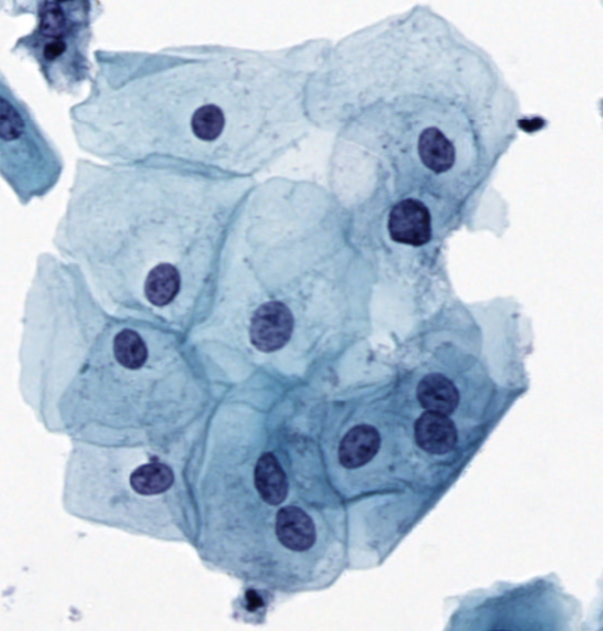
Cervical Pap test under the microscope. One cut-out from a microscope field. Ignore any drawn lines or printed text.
{"finding": "intermediate squamous cell(s)", "category": "normal cellular component"}